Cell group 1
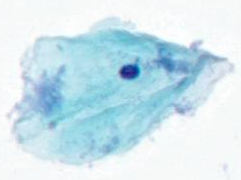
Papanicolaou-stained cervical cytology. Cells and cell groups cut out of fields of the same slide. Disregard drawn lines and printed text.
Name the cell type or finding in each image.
Superficial squamous cell(s). Category: normal cellular component.
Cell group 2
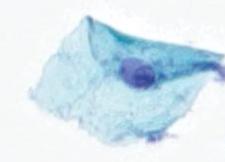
The finding here is intermediate squamous cell(s).
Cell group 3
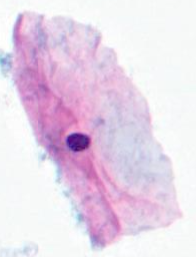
This shows superficial squamous cell(s).
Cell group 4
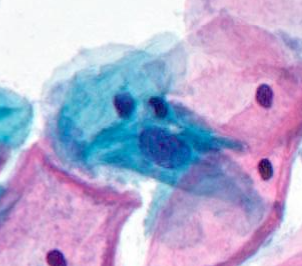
This shows superficial squamous cell(s).
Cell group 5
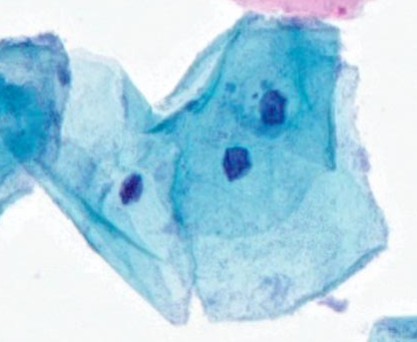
Intermediate squamous cell(s).